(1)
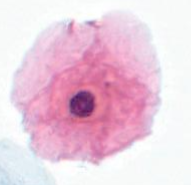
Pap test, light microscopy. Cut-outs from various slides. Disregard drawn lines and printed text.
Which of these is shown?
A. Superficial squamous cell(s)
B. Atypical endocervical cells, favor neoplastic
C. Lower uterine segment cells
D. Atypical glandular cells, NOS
A. Superficial squamous cell(s)
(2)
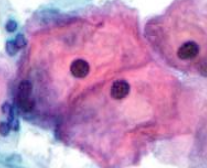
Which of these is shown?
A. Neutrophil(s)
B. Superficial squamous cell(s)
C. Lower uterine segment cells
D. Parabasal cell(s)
B. Superficial squamous cell(s)